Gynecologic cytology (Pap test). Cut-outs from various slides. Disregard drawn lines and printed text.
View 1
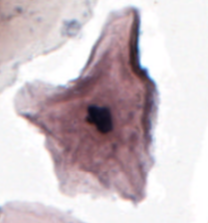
This shows superficial squamous cell(s).
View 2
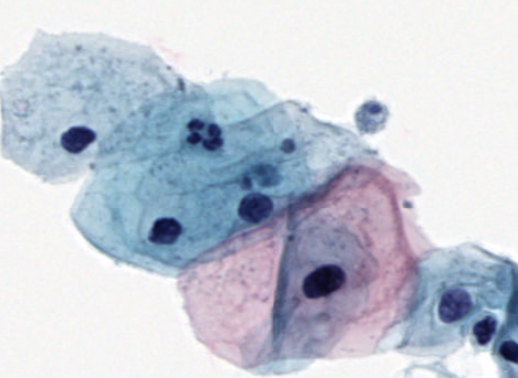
Intermediate squamous cell(s).
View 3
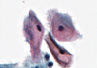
Interpretation: superficial squamous cell(s).
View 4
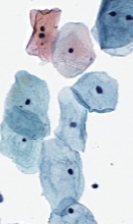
Seen here: superficial squamous cell(s) (category: normal cellular component).
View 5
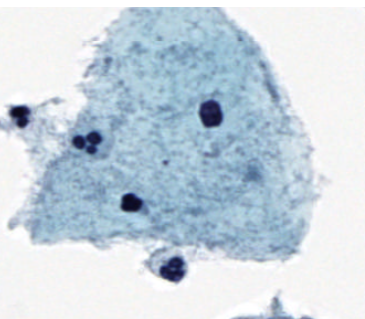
The finding here is superficial squamous cell(s).
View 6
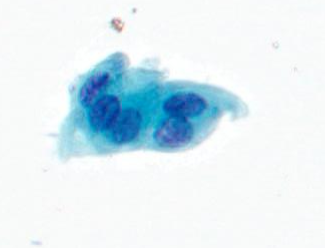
The finding here is squamous metaplasia.